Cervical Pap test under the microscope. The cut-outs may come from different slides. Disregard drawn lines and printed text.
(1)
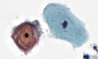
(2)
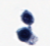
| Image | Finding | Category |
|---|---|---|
| 1 | superficial squamous cell(s) | normal cellular component |
| 2 | basal cell(s) | normal cellular component |